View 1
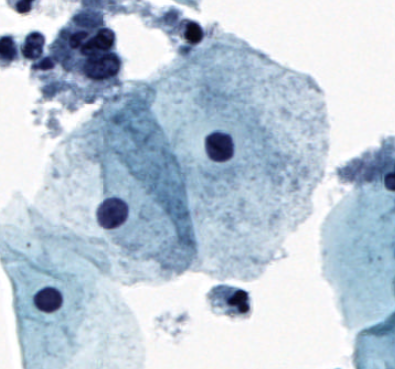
Papanicolaou-stained cervical cytology.
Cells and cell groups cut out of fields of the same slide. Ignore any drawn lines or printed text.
Finding: Gardnerella vaginalis
Category: organism
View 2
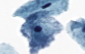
Finding: Gardnerella vaginalis
Category: organism
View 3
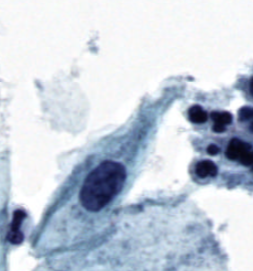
Finding: squamous cell(s) with repair
Category: non-neoplastic finding
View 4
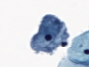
Finding: Gardnerella vaginalis
Category: organism